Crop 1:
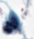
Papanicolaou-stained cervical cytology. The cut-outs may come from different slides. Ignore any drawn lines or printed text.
Squamous metaplasia. Category: non-neoplastic finding.
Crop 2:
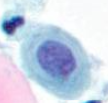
Squamous metaplasia. Category: non-neoplastic finding.
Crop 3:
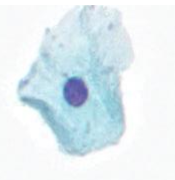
Intermediate squamous cell(s).
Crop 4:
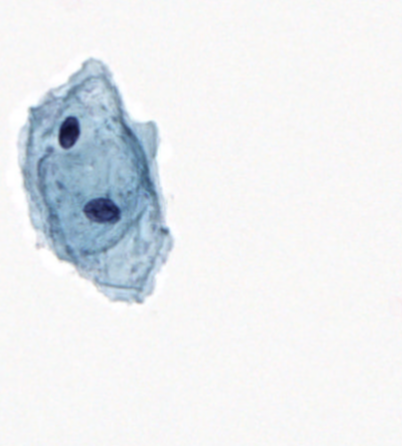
Seen here: intermediate squamous cell(s) (category: normal cellular component).
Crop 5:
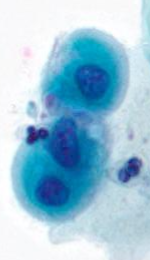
Read as squamous metaplasia.
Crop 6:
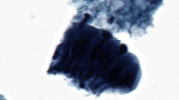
This shows atypical endocervical cells, favor neoplastic.